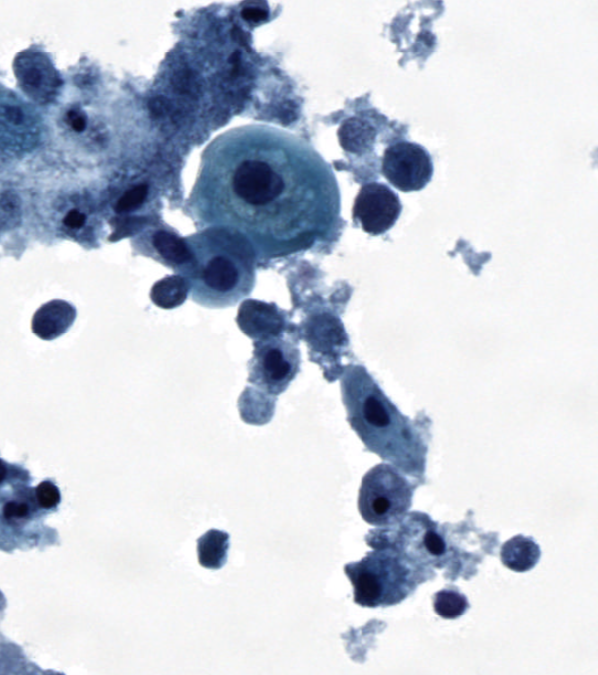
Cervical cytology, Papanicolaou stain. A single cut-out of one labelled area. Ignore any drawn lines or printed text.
The finding here is parabasal cell(s).